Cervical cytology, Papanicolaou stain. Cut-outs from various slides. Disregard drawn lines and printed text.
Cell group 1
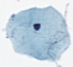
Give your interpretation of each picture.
Read as superficial squamous cell(s).
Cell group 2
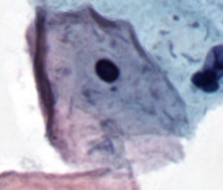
The finding here is superficial squamous cell(s).
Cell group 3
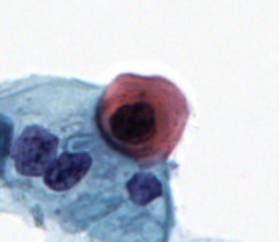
Interpretation: LSIL.